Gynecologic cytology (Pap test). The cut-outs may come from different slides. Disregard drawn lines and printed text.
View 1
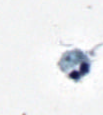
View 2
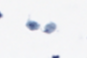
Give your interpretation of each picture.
View 1: polymorphonuclear neutrophil(s)
View 2: Trichomonas vaginalis